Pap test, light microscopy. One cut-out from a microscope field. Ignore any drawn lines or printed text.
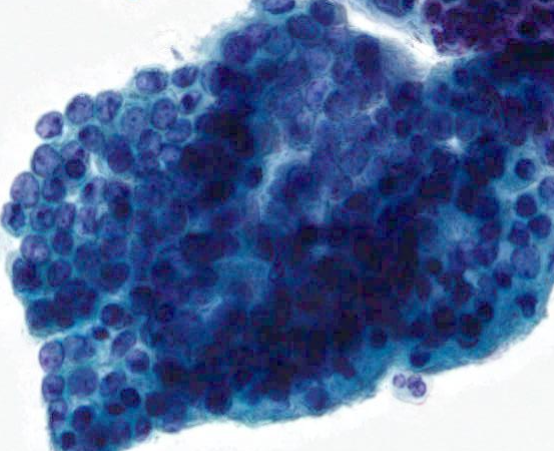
This shows endocervical glandular cell(s).